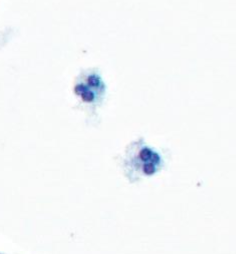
Pap test, light microscopy.
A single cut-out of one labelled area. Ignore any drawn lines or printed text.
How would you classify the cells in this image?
This shows neutrophil(s).